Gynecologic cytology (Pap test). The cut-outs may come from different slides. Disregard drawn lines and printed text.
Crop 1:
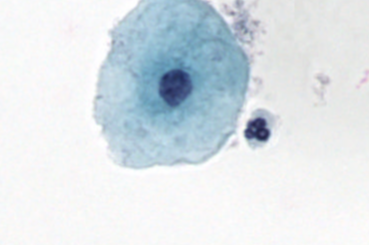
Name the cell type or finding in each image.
Intermediate squamous cell(s). Category: normal cellular component.
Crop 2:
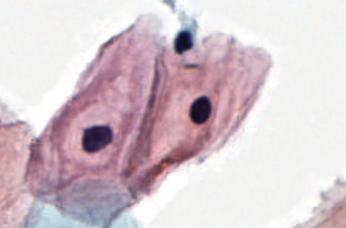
Interpretation: superficial squamous cell(s).